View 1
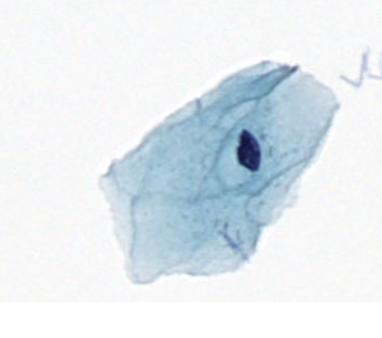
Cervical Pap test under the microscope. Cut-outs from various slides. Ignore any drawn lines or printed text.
Finding: superficial squamous cell(s)
Category: normal cellular component
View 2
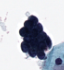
Finding: endometrial cells
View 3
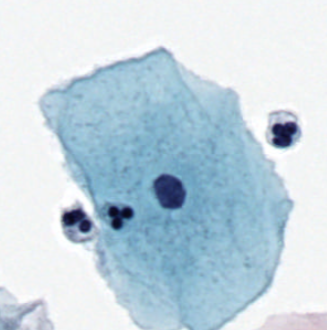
Finding: intermediate squamous cell(s)
Category: normal cellular component
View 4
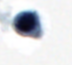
Finding: lymphocyte(s)
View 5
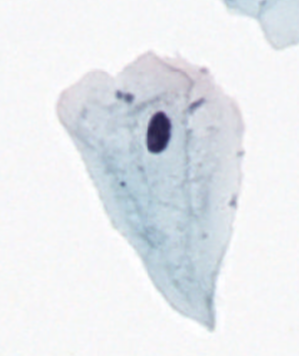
Finding: superficial squamous cell(s)
Category: normal cellular component
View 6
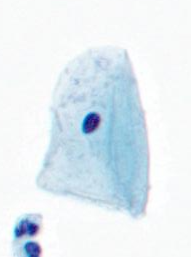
Finding: superficial squamous cell(s)
Category: normal cellular component
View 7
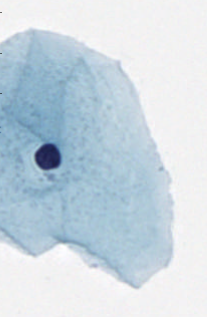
Finding: superficial squamous cell(s)
Category: normal cellular component
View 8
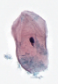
Finding: superficial squamous cell(s)
Category: normal cellular component